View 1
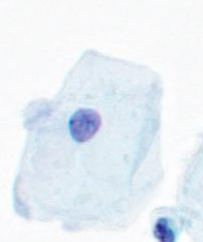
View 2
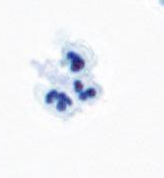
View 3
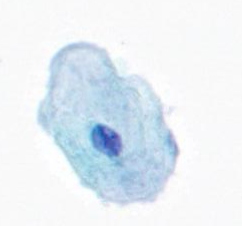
Cervical cytology, Papanicolaou stain.
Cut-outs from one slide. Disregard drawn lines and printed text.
View 1: intermediate squamous cell(s)
View 2: polymorphonuclear neutrophil(s)
View 3: intermediate squamous cell(s)